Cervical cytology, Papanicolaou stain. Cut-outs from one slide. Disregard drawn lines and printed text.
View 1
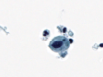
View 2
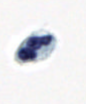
View 1: parabasal cell(s)
View 2: neutrophil(s)